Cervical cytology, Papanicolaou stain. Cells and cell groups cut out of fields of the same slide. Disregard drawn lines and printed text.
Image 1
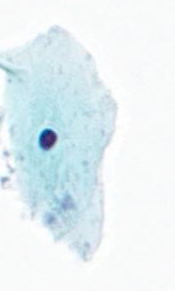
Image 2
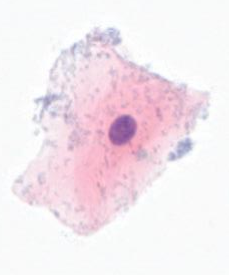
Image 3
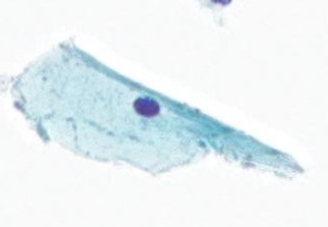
Image 1: superficial squamous cell(s)
Image 2: superficial squamous cell(s)
Image 3: intermediate squamous cell(s)